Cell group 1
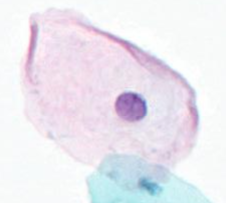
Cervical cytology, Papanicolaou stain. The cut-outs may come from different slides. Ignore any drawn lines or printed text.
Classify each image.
Interpretation: superficial squamous cell(s).
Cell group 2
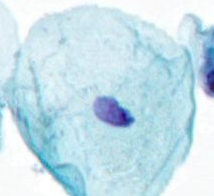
Read as intermediate squamous cell(s).
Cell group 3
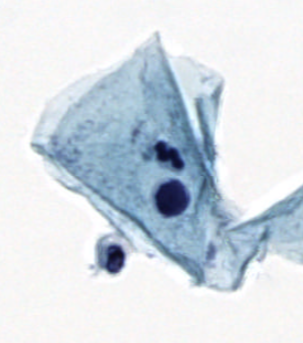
Intermediate squamous cell(s).
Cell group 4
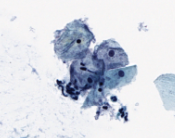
This shows Gardnerella vaginalis (shift in flora suggestive of bacterial vaginosis).